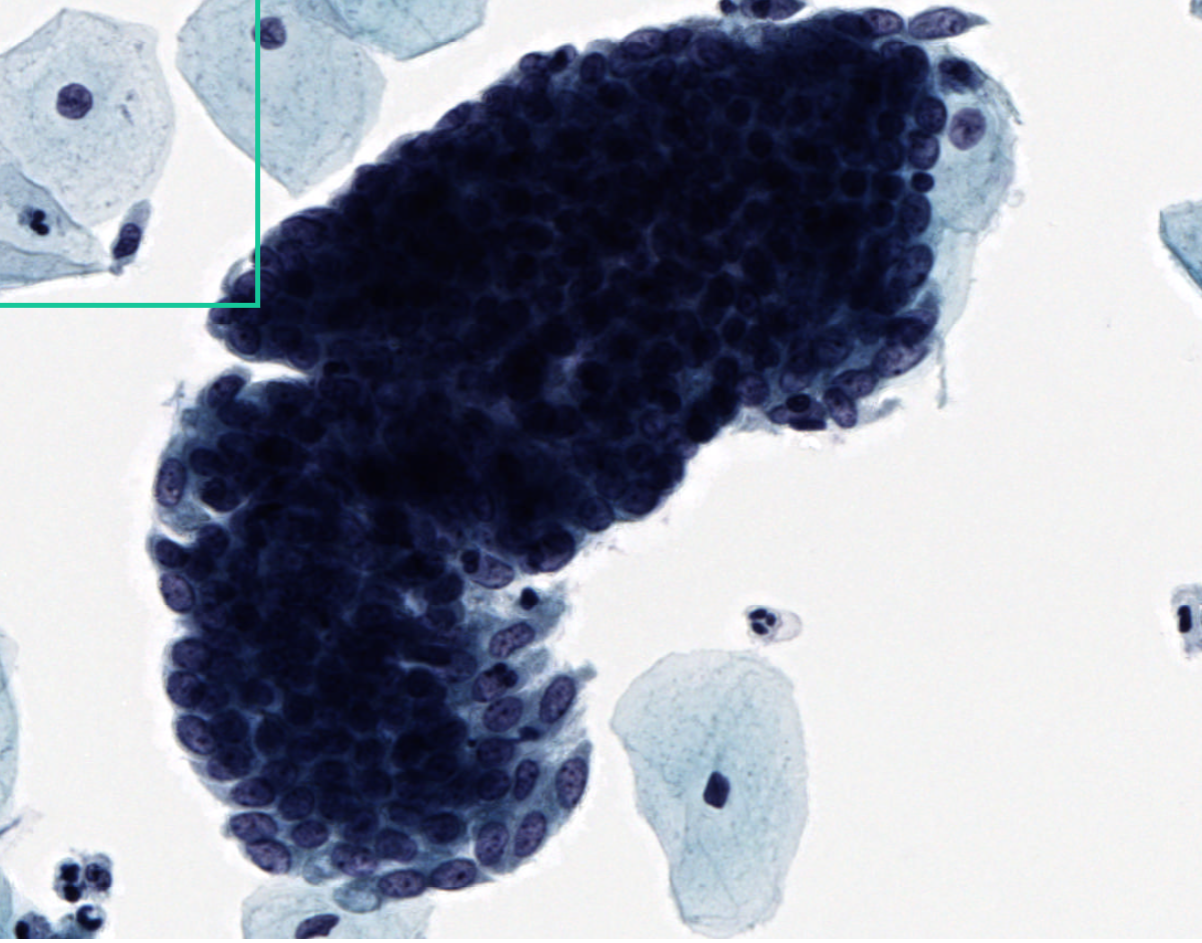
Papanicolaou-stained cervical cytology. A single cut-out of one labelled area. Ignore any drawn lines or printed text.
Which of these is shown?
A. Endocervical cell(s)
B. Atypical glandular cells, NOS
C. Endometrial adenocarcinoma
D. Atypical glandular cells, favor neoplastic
A. Endocervical cell(s)